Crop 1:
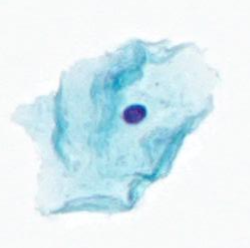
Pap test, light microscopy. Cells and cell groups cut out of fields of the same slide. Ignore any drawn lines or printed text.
Finding: superficial squamous cell(s)
Category: normal cellular component
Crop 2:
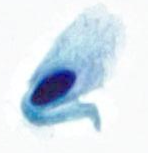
Finding: ASC-US
Category: epithelial cell abnormality, squamous
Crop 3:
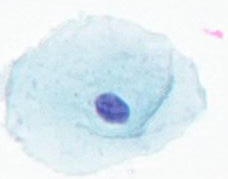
Finding: intermediate squamous cell(s)
Category: normal cellular component
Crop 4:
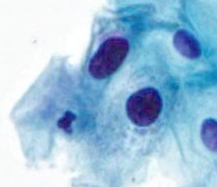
Finding: LSIL
Category: epithelial cell abnormality, squamous